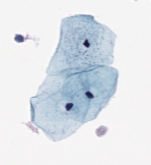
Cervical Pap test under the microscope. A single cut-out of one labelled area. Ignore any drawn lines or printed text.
Finding: intermediate squamous cell(s)
Category: normal cellular component